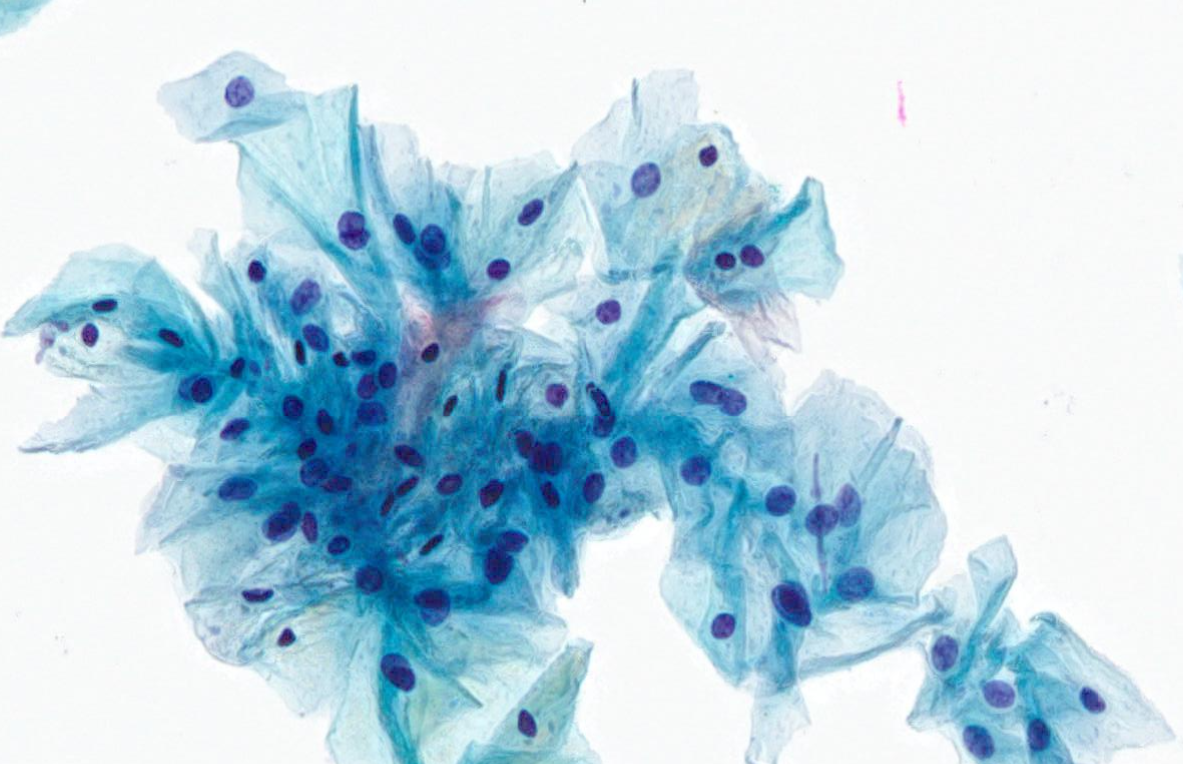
Gynecologic cytology (Pap test).
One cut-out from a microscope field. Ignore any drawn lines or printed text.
Seen here: fungal organisms morphologically consistent with Candida spp. (category: organism).